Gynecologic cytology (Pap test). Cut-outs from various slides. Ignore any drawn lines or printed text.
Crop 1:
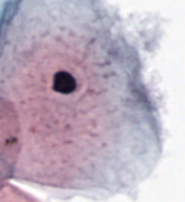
Superficial squamous cell(s). Category: normal cellular component.
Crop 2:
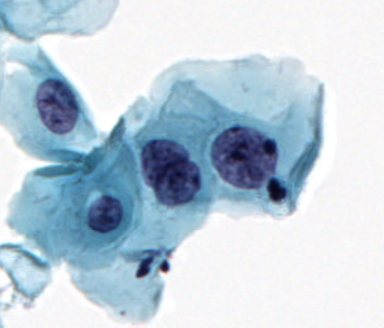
Interpretation: LSIL.
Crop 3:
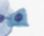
Squamous metaplasia. Category: non-neoplastic finding.
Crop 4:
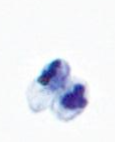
Interpretation: neutrophil(s).